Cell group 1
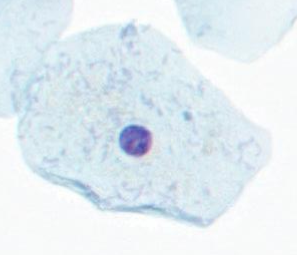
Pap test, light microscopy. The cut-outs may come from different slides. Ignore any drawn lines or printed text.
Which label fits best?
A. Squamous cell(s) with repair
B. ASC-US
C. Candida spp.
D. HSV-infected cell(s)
B. ASC-US
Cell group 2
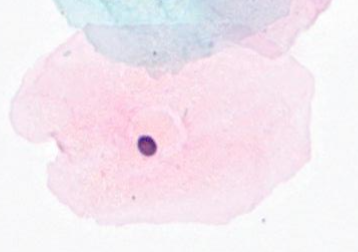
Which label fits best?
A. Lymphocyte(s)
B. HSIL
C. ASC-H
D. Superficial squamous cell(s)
D. Superficial squamous cell(s)
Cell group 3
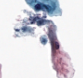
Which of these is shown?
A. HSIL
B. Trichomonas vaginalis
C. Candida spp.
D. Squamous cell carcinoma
B. Trichomonas vaginalis